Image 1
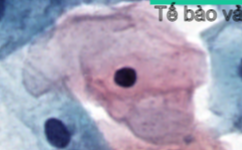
Gynecologic cytology (Pap test).
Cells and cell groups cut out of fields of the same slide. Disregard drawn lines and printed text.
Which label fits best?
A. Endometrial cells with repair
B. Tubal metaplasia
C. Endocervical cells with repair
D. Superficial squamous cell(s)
D. Superficial squamous cell(s)
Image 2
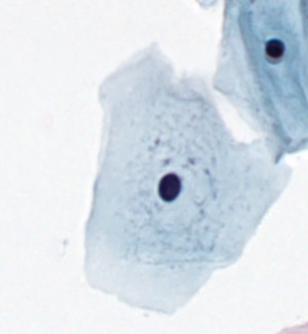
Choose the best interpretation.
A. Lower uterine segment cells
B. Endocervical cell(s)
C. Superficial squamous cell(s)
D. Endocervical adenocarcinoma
C. Superficial squamous cell(s)